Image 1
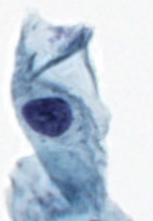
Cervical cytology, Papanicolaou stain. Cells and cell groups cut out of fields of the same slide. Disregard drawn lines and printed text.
The finding here is intermediate squamous cell(s).
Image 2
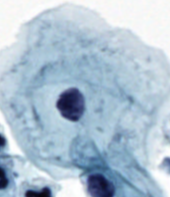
Interpretation: intermediate squamous cell(s).
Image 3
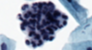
This shows polymorphonuclear neutrophil(s).
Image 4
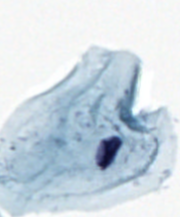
Interpretation: intermediate squamous cell(s).
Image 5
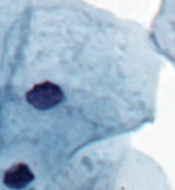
The finding here is superficial squamous cell(s).